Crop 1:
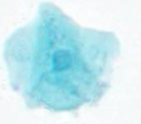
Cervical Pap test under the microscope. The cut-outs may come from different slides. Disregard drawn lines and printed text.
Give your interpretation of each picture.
Superficial squamous cell(s).
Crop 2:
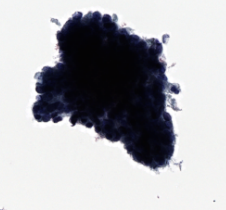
HSIL.
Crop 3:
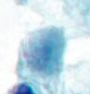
Seen here: Trichomonas vaginalis (category: organism).